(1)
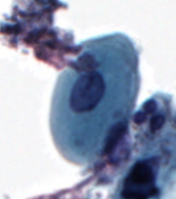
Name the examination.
Gynecologic cytology (Pap test).
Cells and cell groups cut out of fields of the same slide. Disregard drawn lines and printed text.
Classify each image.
This shows squamous metaplasia.
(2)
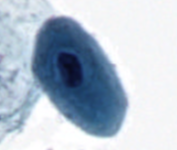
Interpretation: squamous metaplasia.
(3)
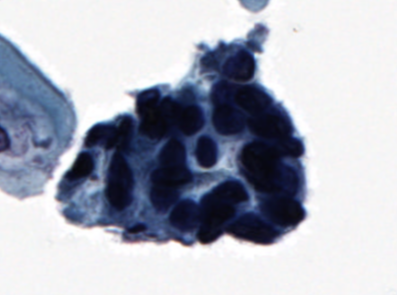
The finding here is atypical endocervical cells, NOS.
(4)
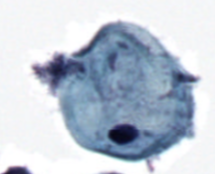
Superficial squamous cell(s). Category: normal cellular component.
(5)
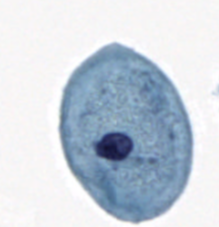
Interpretation: squamous metaplasia.
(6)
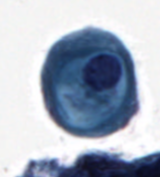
Interpretation: atypical squamous cells of undetermined significance (ASC-US).